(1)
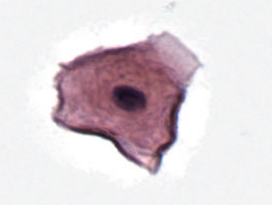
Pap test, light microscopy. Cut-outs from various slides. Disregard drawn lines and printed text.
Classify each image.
Seen here: superficial squamous cell(s) (category: normal cellular component).
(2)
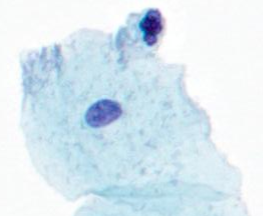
Read as intermediate squamous cell(s).
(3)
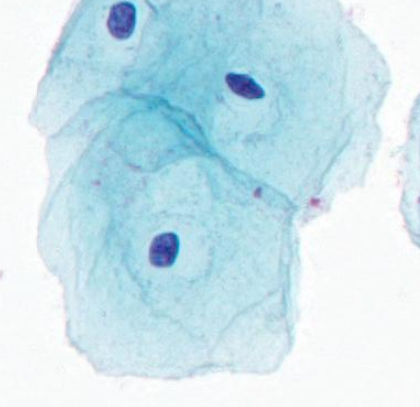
The finding here is intermediate squamous cell(s).
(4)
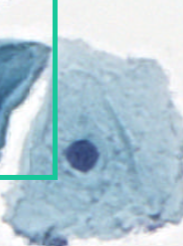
Intermediate squamous cell(s). Category: normal cellular component.
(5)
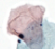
Seen here: superficial squamous cell(s) (category: normal cellular component).
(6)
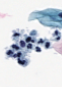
The finding here is neutrophil(s).